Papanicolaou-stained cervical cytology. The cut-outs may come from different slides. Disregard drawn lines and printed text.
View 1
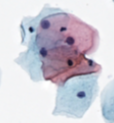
Finding: intermediate squamous cell(s)
Category: normal cellular component
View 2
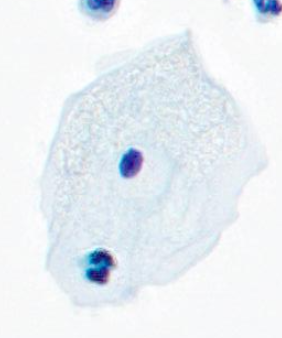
Finding: superficial squamous cell(s)
Category: normal cellular component